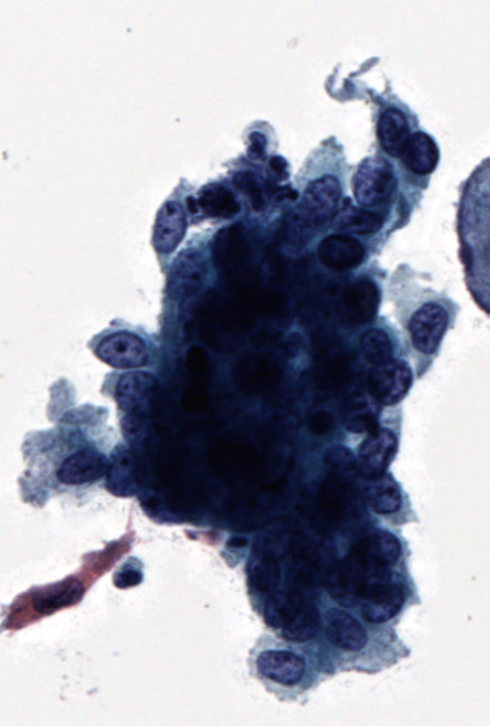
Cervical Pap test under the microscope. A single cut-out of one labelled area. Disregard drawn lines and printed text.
{"finding": "HSIL", "category": "epithelial cell abnormality, squamous"}